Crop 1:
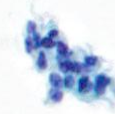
Gynecologic cytology (Pap test).
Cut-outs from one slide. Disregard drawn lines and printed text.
The finding here is neutrophil(s).
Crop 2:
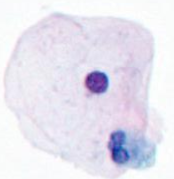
Interpretation: superficial squamous cell(s).
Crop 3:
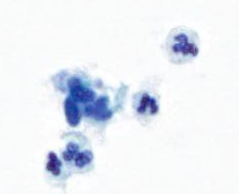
The finding here is neutrophil(s).
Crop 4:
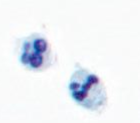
Read as neutrophil(s).
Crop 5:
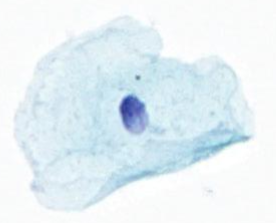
Read as intermediate squamous cell(s).